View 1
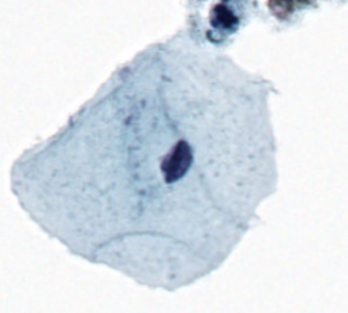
Cervical Pap test under the microscope.
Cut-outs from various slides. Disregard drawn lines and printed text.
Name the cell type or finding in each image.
Interpretation: superficial squamous cell(s).
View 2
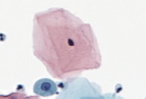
This shows superficial squamous cell(s).
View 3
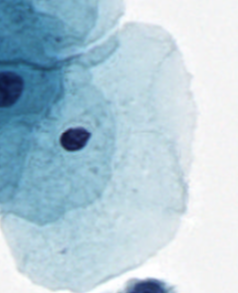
Seen here: superficial squamous cell(s) (category: normal cellular component).
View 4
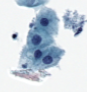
The finding here is squamous metaplasia.
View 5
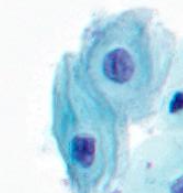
This shows squamous metaplasia.
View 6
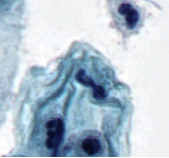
Intermediate squamous cell(s).